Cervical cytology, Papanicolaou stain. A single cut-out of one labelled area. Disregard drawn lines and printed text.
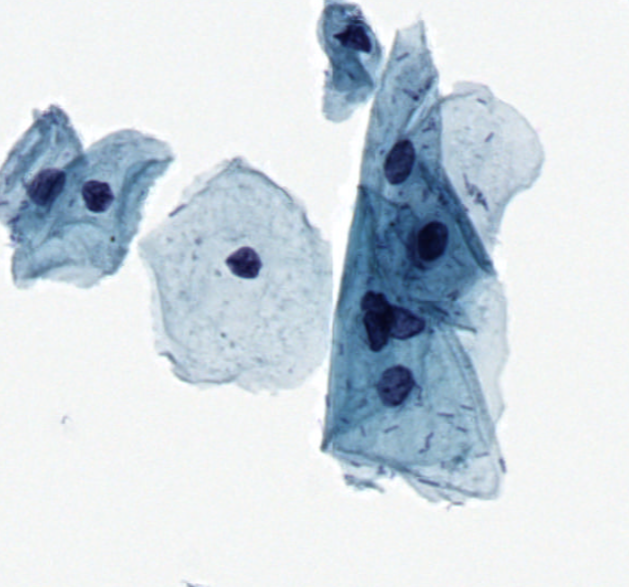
Interpretation: intermediate squamous cell(s).